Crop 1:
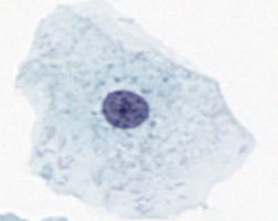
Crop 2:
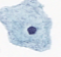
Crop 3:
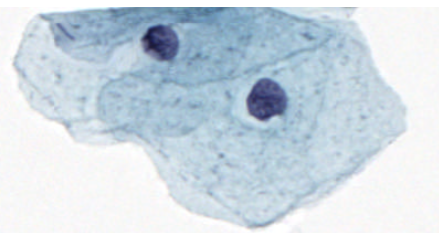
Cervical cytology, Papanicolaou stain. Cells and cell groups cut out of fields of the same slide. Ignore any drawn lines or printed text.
Crop 1: intermediate squamous cell(s)
Crop 2: intermediate squamous cell(s)
Crop 3: intermediate squamous cell(s)